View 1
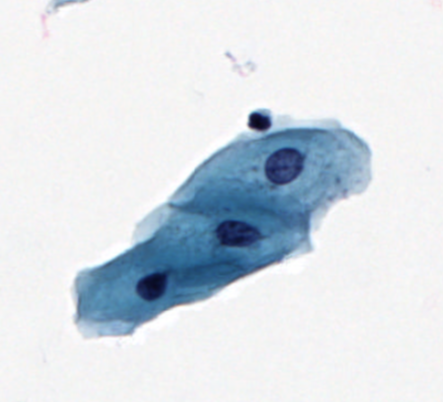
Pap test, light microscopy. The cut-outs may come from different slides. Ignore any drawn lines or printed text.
Intermediate squamous cell(s).
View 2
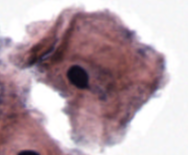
Superficial squamous cell(s).
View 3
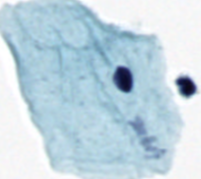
Superficial squamous cell(s). Category: normal cellular component.